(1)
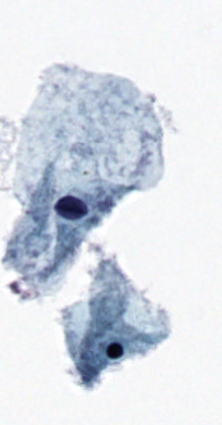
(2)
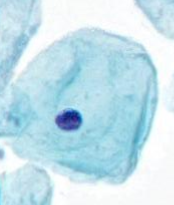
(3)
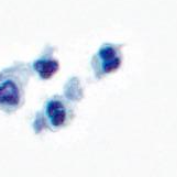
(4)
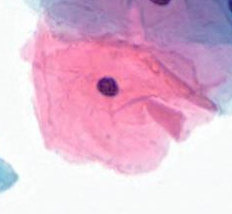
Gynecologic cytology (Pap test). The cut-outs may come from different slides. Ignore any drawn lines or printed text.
{"image_1": "intermediate squamous cell(s)", "image_2": "intermediate squamous cell(s)", "image_3": "neutrophil(s)", "image_4": "superficial squamous cell(s)"}